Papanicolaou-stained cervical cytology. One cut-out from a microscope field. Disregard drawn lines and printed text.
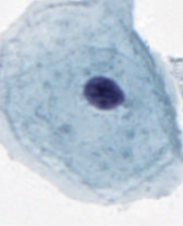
Intermediate squamous cell(s). Category: normal cellular component.